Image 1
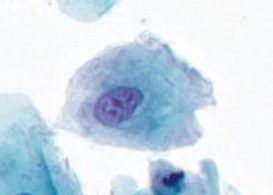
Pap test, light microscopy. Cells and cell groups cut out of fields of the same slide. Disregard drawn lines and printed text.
Finding: squamous cell(s) with repair
Category: non-neoplastic finding
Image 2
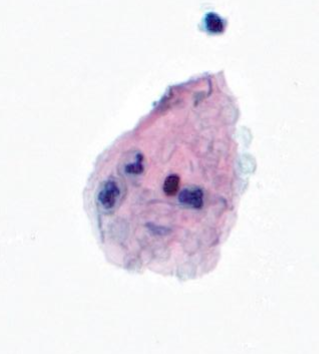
Finding: superficial squamous cell(s)
Category: normal cellular component
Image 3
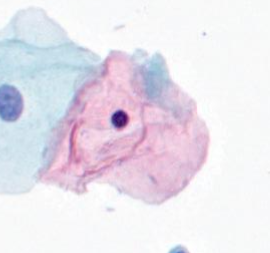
Finding: superficial squamous cell(s)
Category: normal cellular component
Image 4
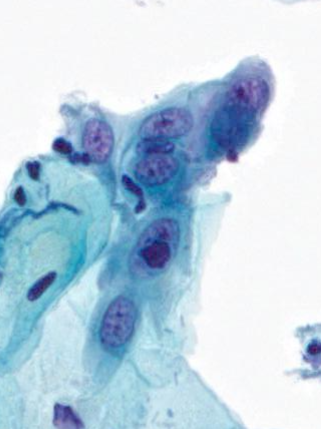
Finding: cellular changes consistent with cytomegalovirus
Category: organism
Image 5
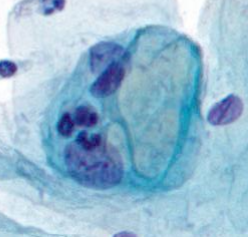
Finding: squamous cell(s) with repair
Category: non-neoplastic finding
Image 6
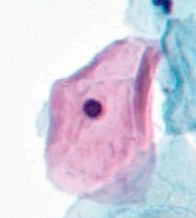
Finding: superficial squamous cell(s)
Category: normal cellular component
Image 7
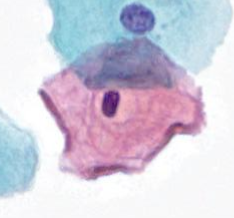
Finding: superficial squamous cell(s)
Category: normal cellular component
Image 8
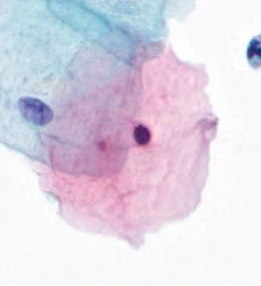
Finding: superficial squamous cell(s)
Category: normal cellular component